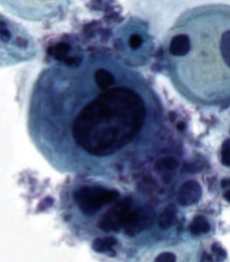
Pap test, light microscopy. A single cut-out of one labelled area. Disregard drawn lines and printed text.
Interpretation: high-grade squamous intraepithelial lesion (HSIL).